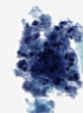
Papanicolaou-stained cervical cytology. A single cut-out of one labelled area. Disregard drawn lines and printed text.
{"finding": "neutrophil(s)"}